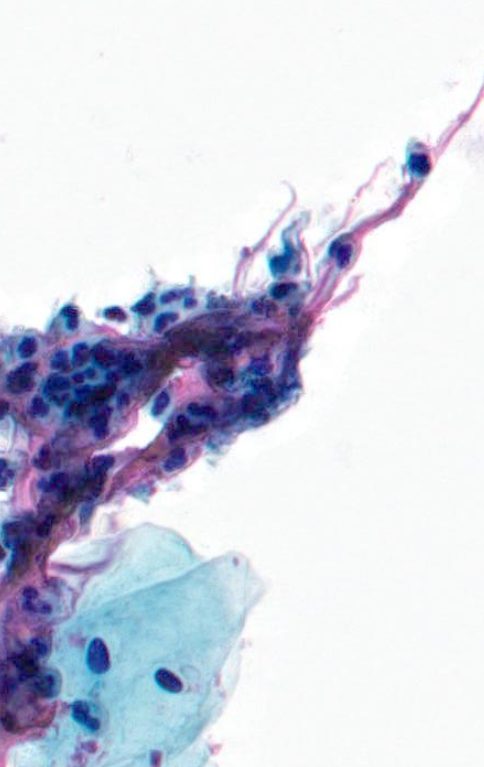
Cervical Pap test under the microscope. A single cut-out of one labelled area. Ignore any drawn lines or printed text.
This shows neutrophil(s).